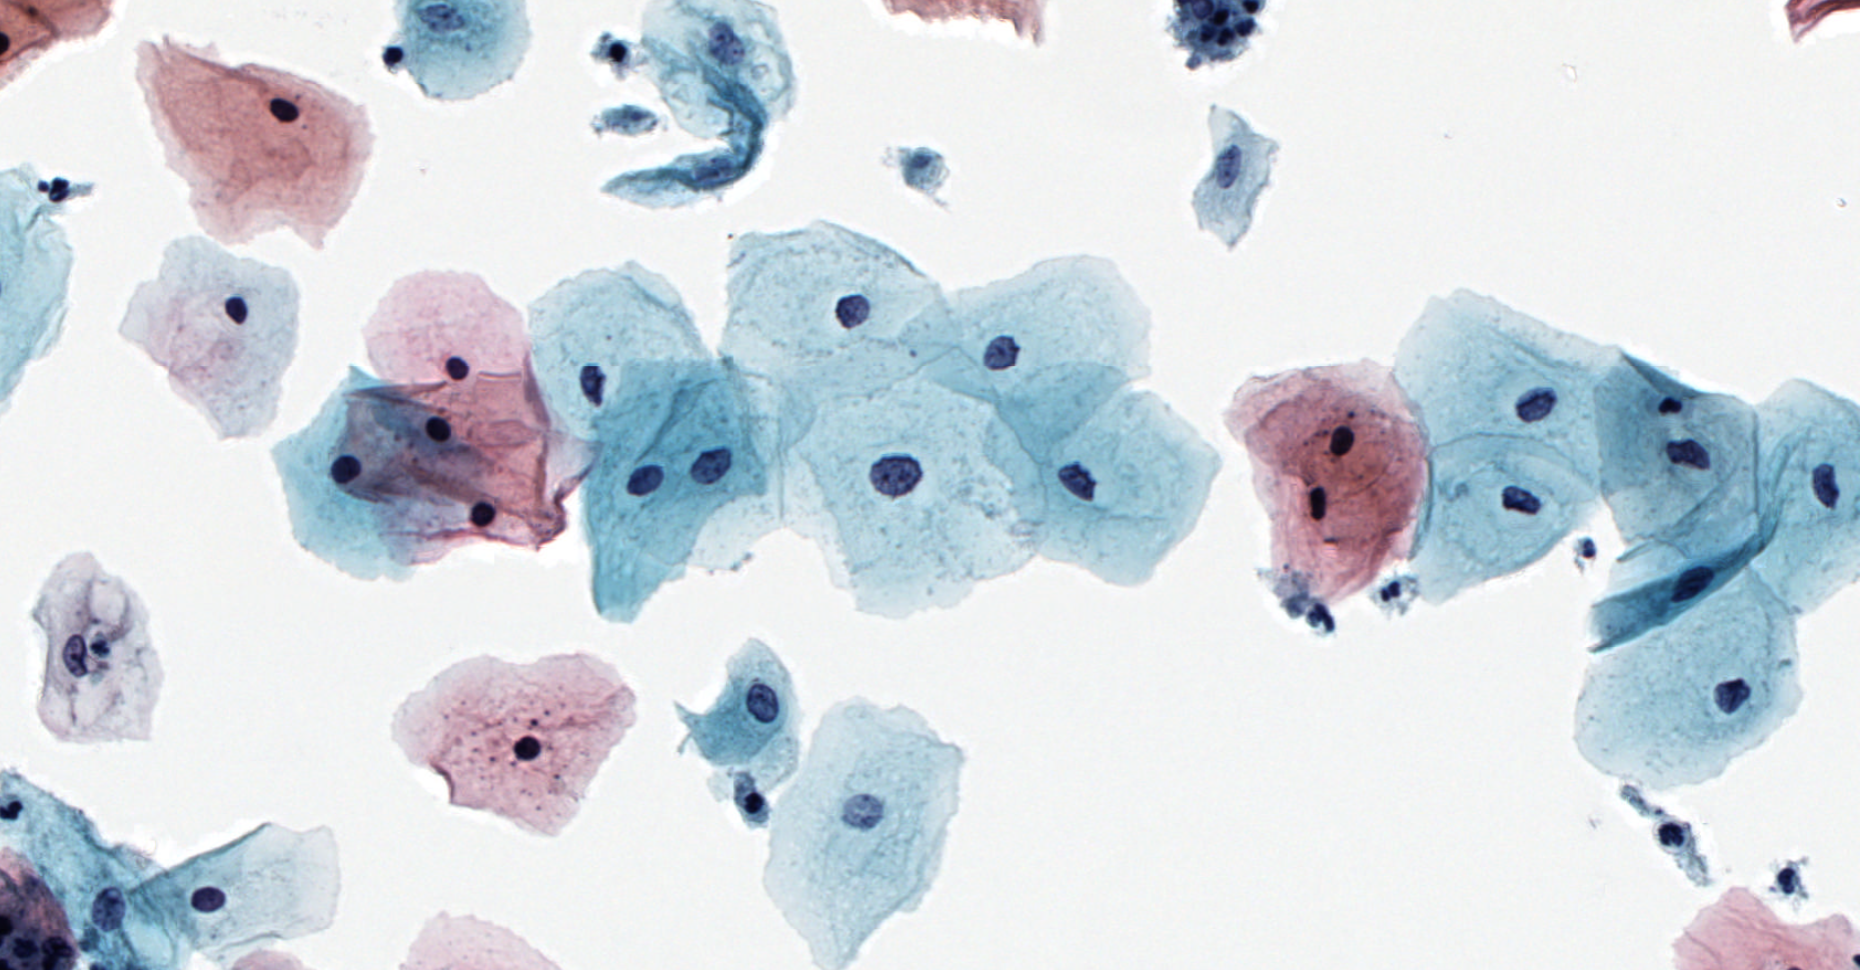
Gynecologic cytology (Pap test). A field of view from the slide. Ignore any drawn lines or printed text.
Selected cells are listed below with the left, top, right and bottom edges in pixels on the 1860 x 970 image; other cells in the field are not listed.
1. Superficial squamous cell(s): left=88, top=187, right=407, bottom=493
2. Intermediate squamous cell(s): left=636, top=192, right=1235, bottom=674
3. Intermediate squamous cell(s): left=1400, top=221, right=1815, bottom=658